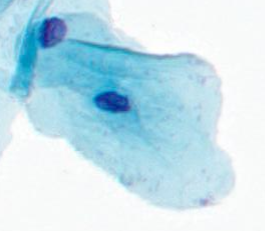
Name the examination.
Pap test, light microscopy.
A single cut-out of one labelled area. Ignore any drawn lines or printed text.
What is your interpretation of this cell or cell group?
Interpretation: intermediate squamous cell(s).